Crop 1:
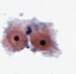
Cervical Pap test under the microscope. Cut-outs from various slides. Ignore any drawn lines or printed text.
Seen here: shift in flora suggestive of bacterial vaginosis (category: organism).
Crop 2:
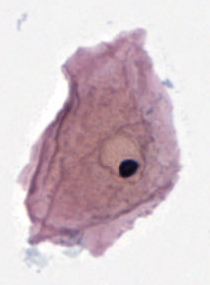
The finding here is superficial squamous cell(s).
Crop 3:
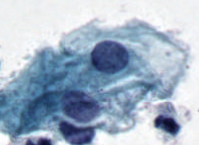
Intermediate squamous cell(s).
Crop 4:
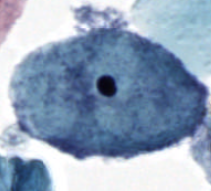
Interpretation: shift in flora suggestive of bacterial vaginosis.
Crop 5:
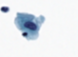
Seen here: LSIL (category: epithelial cell abnormality, squamous).